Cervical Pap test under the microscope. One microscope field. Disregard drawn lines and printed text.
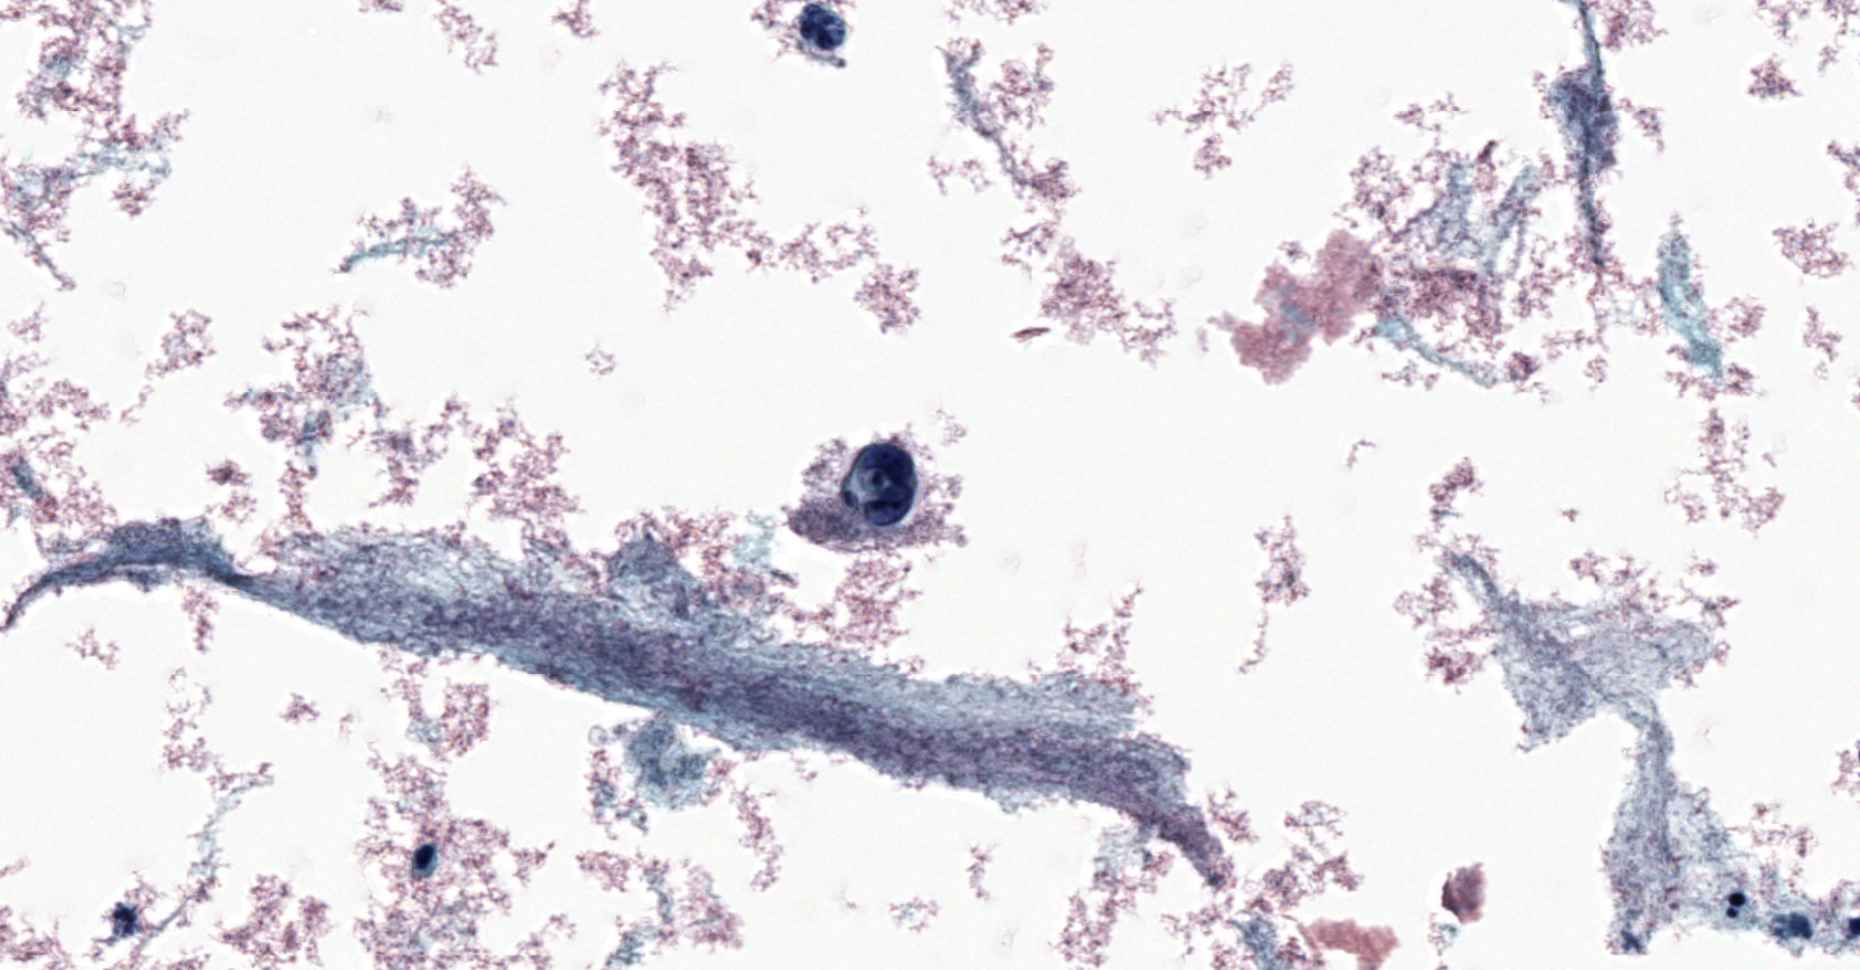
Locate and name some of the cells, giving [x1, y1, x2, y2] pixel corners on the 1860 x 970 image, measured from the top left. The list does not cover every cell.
Endocervical adenocarcinoma at [802, 401, 972, 584]